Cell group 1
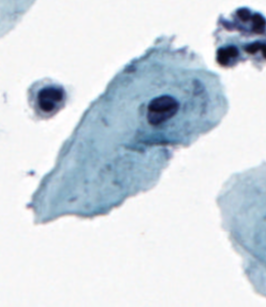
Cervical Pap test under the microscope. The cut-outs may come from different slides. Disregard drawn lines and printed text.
The finding here is intermediate squamous cell(s).
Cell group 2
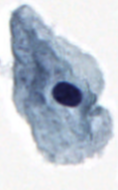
This shows intermediate squamous cell(s).
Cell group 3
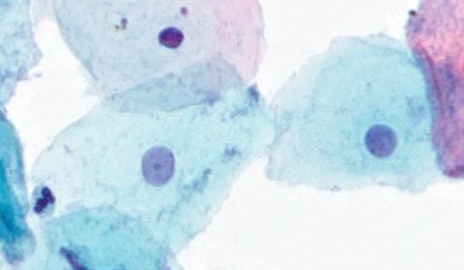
Read as intermediate squamous cell(s).
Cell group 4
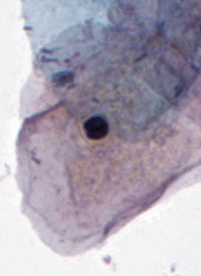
Read as superficial squamous cell(s).
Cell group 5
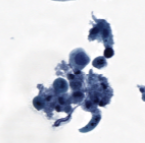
The finding here is squamous metaplasia.
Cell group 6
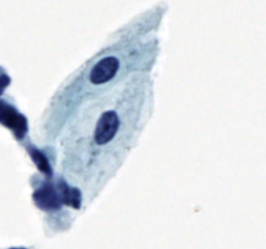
This shows intermediate squamous cell(s).